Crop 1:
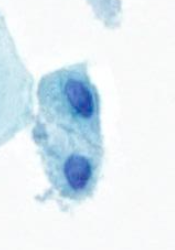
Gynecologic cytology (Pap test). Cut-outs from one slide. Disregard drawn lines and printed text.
Finding: squamous metaplasia
Category: non-neoplastic finding
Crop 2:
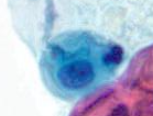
Finding: squamous metaplasia
Category: non-neoplastic finding
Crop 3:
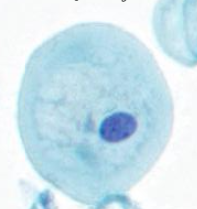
Finding: intermediate squamous cell(s)
Category: normal cellular component
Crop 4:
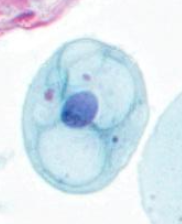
Finding: intermediate squamous cell(s)
Category: normal cellular component
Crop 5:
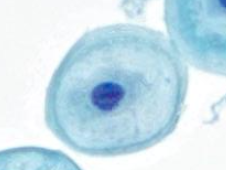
Finding: intermediate squamous cell(s)
Category: normal cellular component